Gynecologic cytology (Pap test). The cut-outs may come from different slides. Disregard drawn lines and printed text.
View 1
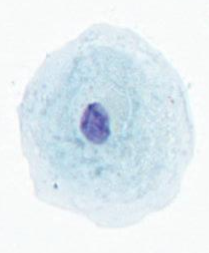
Finding: intermediate squamous cell(s)
Category: normal cellular component
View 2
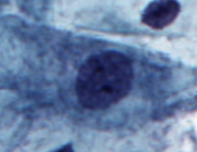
Finding: ASC-US
Category: epithelial cell abnormality, squamous
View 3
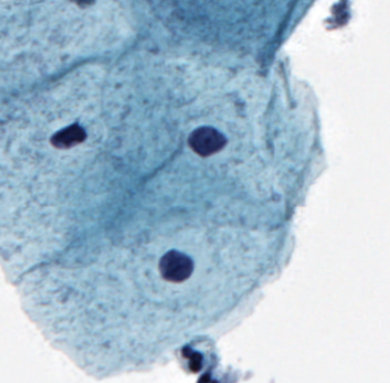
Finding: intermediate squamous cell(s)
Category: normal cellular component
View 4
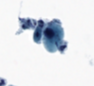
Finding: squamous metaplasia
Category: non-neoplastic finding